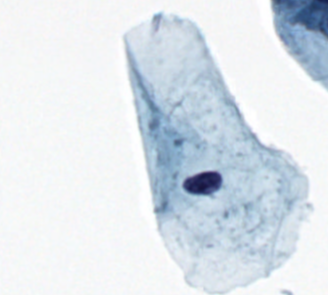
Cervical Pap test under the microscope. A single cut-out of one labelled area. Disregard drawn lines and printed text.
Intermediate squamous cell(s). Category: normal cellular component.